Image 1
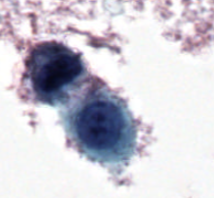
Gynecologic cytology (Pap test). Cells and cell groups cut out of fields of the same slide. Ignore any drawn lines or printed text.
Interpretation: atypical glandular cells, NOS.
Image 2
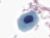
Seen here: squamous metaplasia (category: non-neoplastic finding).
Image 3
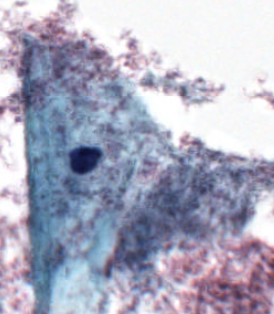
The finding here is intermediate squamous cell(s).